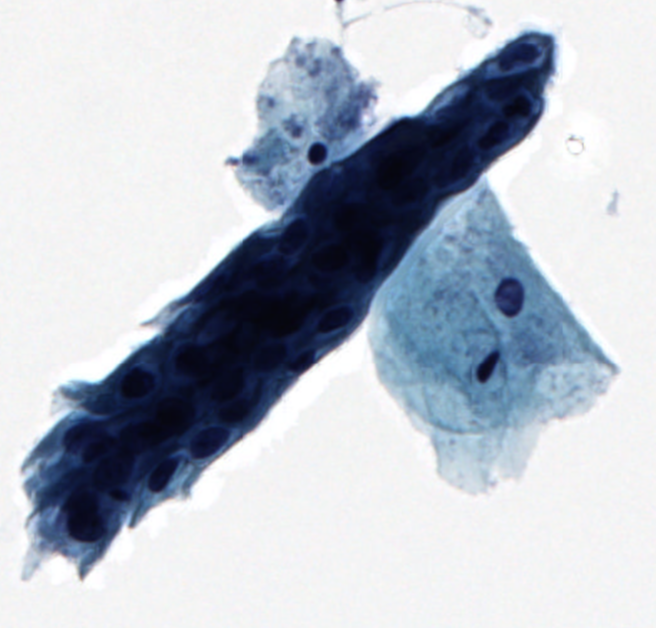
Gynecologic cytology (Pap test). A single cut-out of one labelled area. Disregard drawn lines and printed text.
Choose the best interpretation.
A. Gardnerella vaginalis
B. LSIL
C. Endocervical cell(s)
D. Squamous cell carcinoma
C. Endocervical cell(s)